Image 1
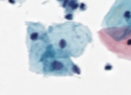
Pap test, light microscopy.
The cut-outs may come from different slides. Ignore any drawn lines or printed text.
Finding: intermediate squamous cell(s)
Category: normal cellular component
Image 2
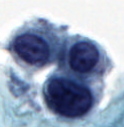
Finding: high-grade squamous intraepithelial lesion (HSIL)
Category: epithelial cell abnormality, squamous